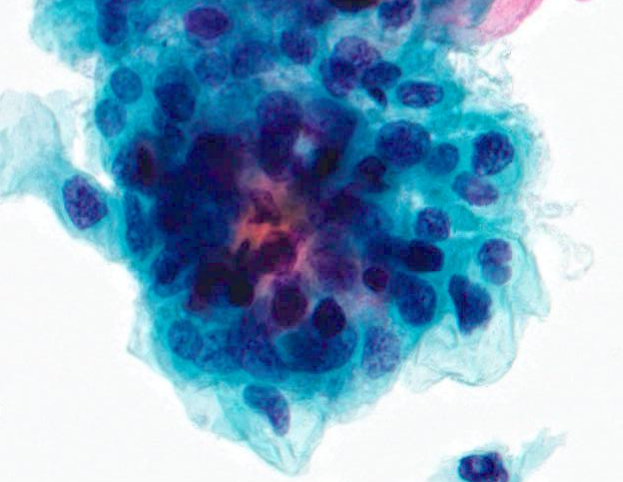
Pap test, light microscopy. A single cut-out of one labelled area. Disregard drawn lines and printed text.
{"finding": "ASC-H", "category": "epithelial cell abnormality, squamous"}